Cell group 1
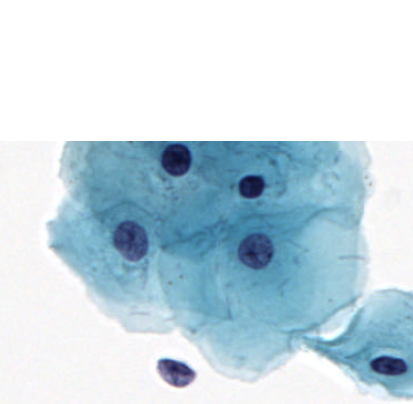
Pap test, light microscopy.
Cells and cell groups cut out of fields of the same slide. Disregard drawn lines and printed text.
Intermediate squamous cell(s). Category: normal cellular component.
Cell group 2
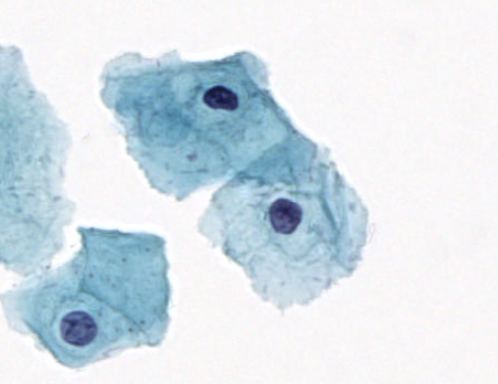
Intermediate squamous cell(s).
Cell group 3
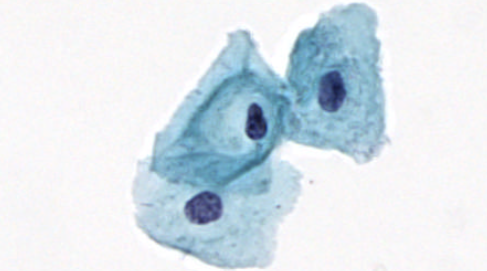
This shows intermediate squamous cell(s).
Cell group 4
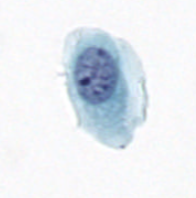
ASC-US. Category: epithelial cell abnormality, squamous.
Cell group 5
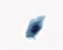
Seen here: ASC-US (category: epithelial cell abnormality, squamous).
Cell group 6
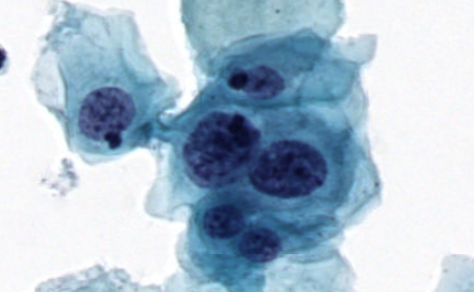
Seen here: ASC-H (category: epithelial cell abnormality, squamous).